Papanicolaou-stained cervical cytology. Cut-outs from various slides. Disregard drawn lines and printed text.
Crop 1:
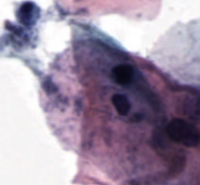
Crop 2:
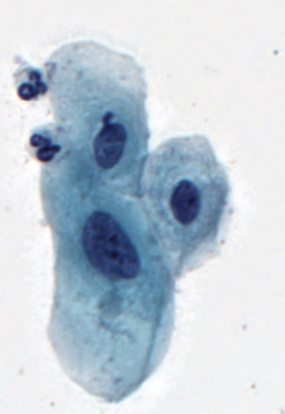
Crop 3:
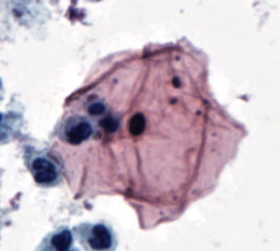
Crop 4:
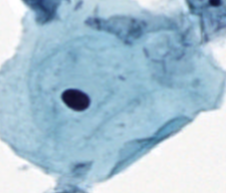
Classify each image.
Crop 1: superficial squamous cell(s)
Crop 2: LSIL
Crop 3: superficial squamous cell(s)
Crop 4: superficial squamous cell(s)